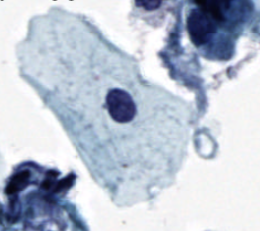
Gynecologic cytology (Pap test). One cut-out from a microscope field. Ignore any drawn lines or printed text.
Interpretation: intermediate squamous cell(s).